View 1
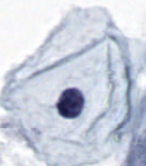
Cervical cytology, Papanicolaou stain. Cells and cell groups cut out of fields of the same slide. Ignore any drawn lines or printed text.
{"finding": "intermediate squamous cell(s)", "category": "normal cellular component"}
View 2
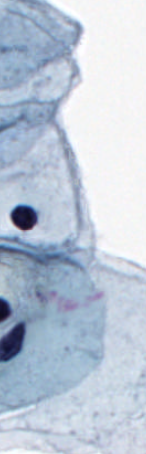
{"finding": "intermediate squamous cell(s)", "category": "normal cellular component"}
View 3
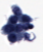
{"finding": "endometrial cells"}